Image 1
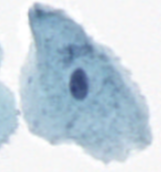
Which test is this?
Cervical Pap test under the microscope.
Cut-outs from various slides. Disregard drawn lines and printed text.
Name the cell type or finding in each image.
The finding here is superficial squamous cell(s).
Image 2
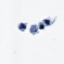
Read as Trichomonas vaginalis.
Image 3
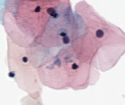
Read as superficial squamous cell(s).
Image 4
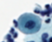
Read as parabasal cell(s).
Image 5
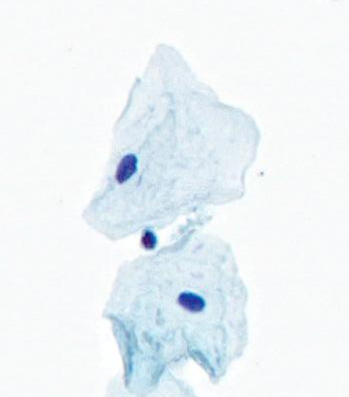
Superficial squamous cell(s).